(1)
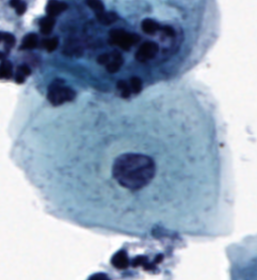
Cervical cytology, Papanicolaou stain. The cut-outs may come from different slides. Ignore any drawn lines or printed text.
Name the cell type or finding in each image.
Read as intermediate squamous cell(s).
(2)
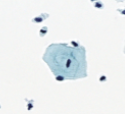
Intermediate squamous cell(s). Category: normal cellular component.
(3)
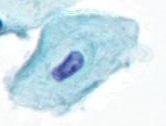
This shows intermediate squamous cell(s).
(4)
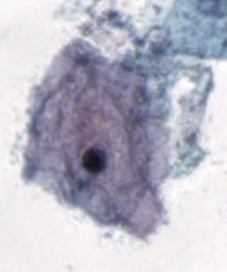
The finding here is superficial squamous cell(s).